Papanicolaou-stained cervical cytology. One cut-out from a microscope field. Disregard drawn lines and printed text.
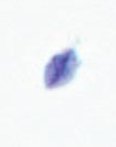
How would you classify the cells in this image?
The finding here is lymphocyte(s).